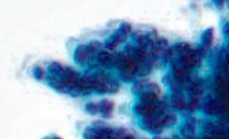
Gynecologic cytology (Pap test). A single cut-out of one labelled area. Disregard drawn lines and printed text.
Finding: polymorphonuclear neutrophil(s)